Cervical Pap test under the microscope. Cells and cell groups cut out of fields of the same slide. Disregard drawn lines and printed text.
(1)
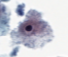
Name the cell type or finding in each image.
Gardnerella vaginalis. Category: organism.
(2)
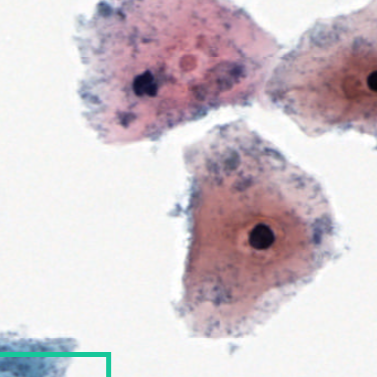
The finding here is Gardnerella vaginalis.
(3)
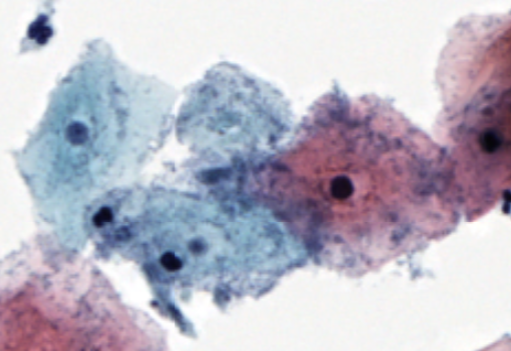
This shows Gardnerella vaginalis.